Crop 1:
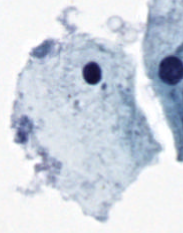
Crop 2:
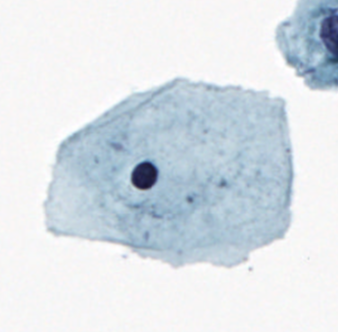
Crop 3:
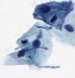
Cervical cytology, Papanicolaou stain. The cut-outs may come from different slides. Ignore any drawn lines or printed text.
Crop 1: superficial squamous cell(s)
Crop 2: superficial squamous cell(s)
Crop 3: Candida spp.